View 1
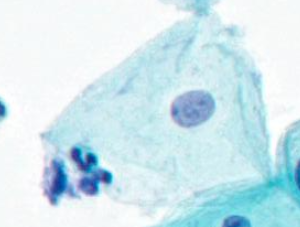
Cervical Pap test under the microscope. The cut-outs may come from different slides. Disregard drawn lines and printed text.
Finding: intermediate squamous cell(s)
Category: normal cellular component
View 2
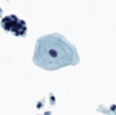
Finding: intermediate squamous cell(s)
Category: normal cellular component
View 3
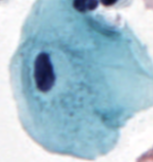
Finding: superficial squamous cell(s)
Category: normal cellular component
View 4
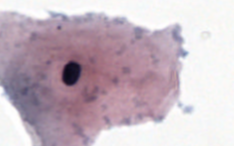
Finding: superficial squamous cell(s)
Category: normal cellular component
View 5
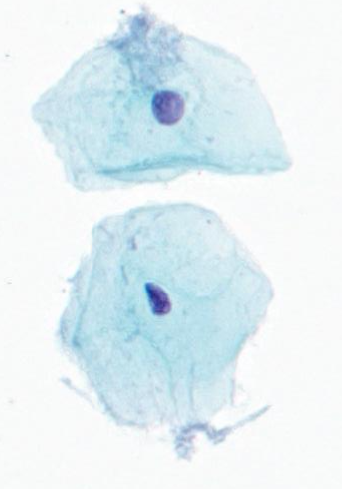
Finding: intermediate squamous cell(s)
Category: normal cellular component